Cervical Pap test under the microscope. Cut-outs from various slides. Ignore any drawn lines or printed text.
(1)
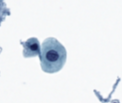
Parabasal cell(s). Category: normal cellular component.
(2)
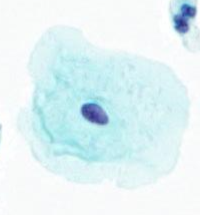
The finding here is superficial squamous cell(s).
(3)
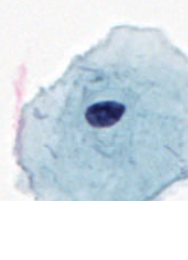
This shows intermediate squamous cell(s).
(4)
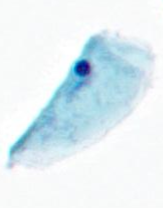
Superficial squamous cell(s). Category: normal cellular component.
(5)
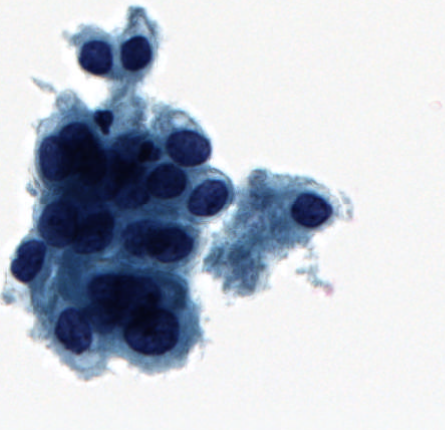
The finding here is squamous metaplasia.
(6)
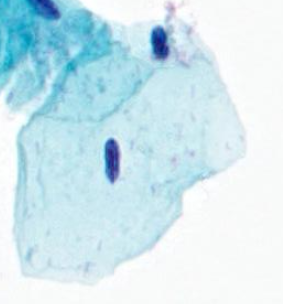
Superficial squamous cell(s).